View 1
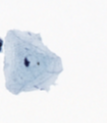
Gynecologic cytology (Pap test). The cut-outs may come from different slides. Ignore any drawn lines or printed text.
Seen here: superficial squamous cell(s) (category: normal cellular component).
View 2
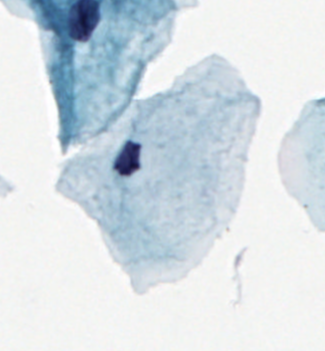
Interpretation: intermediate squamous cell(s).
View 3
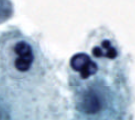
Read as neutrophil(s).
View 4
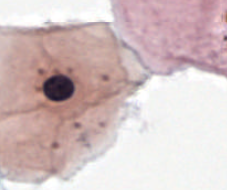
Superficial squamous cell(s). Category: normal cellular component.
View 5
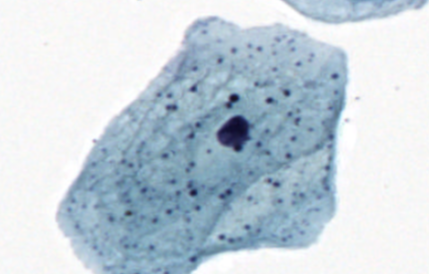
Superficial squamous cell(s). Category: normal cellular component.